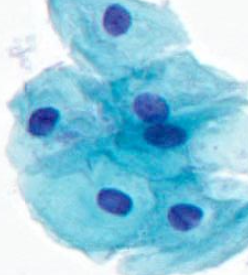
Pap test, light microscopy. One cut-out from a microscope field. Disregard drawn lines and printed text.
Seen here: intermediate squamous cell(s) (category: normal cellular component).